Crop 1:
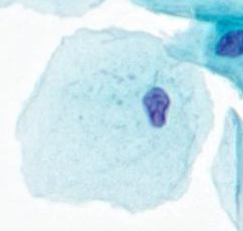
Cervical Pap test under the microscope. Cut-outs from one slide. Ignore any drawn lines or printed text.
The finding here is intermediate squamous cell(s).
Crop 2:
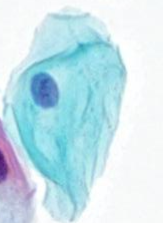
Seen here: intermediate squamous cell(s) (category: normal cellular component).
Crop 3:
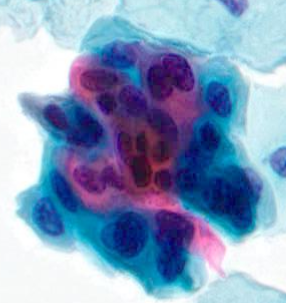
Atypical squamous cells of undetermined significance (ASC-US).
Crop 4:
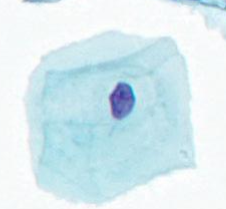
Intermediate squamous cell(s). Category: normal cellular component.
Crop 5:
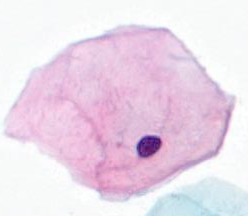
Interpretation: superficial squamous cell(s).